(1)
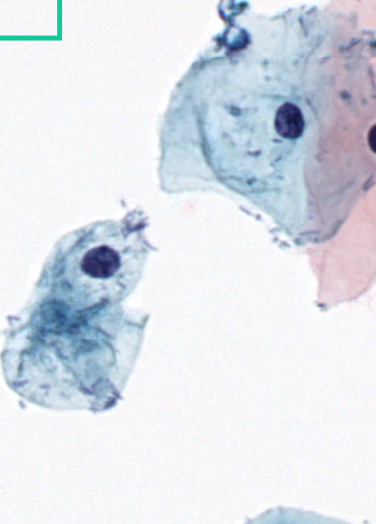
Pap test, light microscopy.
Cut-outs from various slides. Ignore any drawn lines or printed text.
Finding: intermediate squamous cell(s)
Category: normal cellular component
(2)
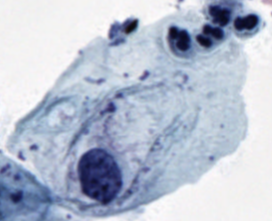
Finding: ASC-US
Category: epithelial cell abnormality, squamous
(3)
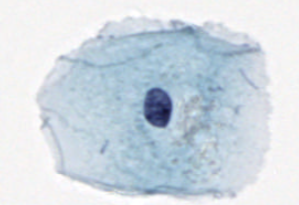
Finding: intermediate squamous cell(s)
Category: normal cellular component
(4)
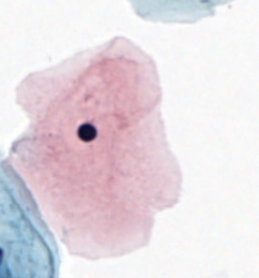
Finding: superficial squamous cell(s)
Category: normal cellular component